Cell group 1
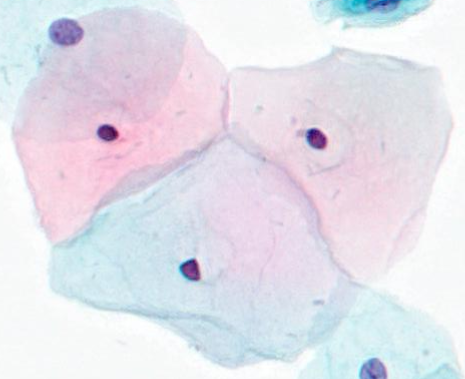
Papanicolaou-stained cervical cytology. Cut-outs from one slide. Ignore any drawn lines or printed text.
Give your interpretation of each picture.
The finding here is superficial squamous cell(s).
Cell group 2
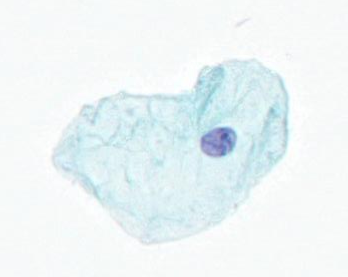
Intermediate squamous cell(s).